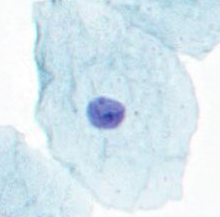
Papanicolaou-stained cervical cytology.
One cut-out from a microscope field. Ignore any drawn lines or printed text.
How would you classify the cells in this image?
Interpretation: intermediate squamous cell(s).